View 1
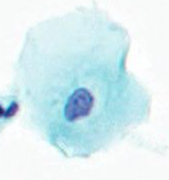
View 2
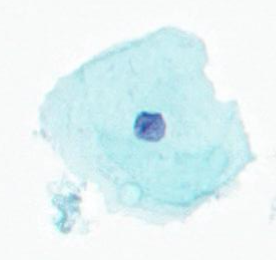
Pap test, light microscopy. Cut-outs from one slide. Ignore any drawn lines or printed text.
View 1: intermediate squamous cell(s)
View 2: intermediate squamous cell(s)